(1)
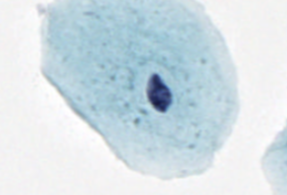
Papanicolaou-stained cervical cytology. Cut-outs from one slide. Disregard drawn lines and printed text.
Finding: superficial squamous cell(s)
Category: normal cellular component
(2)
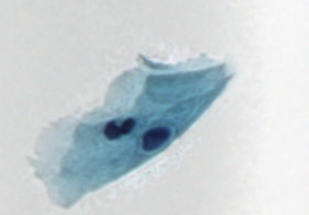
Finding: superficial squamous cell(s)
Category: normal cellular component
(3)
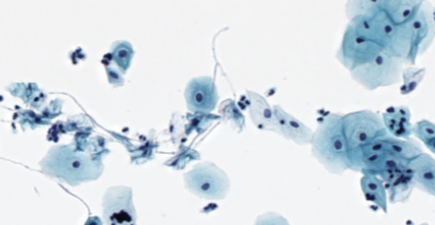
Finding: fungal organisms morphologically consistent with Candida spp.
Category: organism
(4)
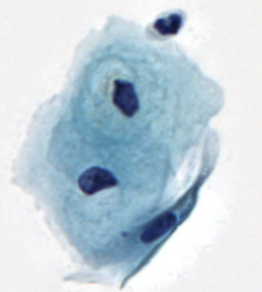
Finding: superficial squamous cell(s)
Category: normal cellular component
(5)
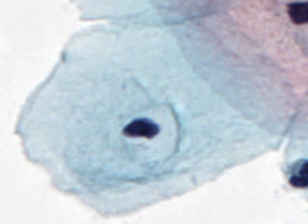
Finding: superficial squamous cell(s)
Category: normal cellular component